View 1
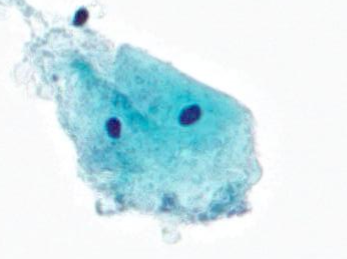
Papanicolaou-stained cervical cytology.
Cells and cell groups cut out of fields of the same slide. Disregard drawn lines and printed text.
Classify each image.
Seen here: intermediate squamous cell(s) (category: normal cellular component).
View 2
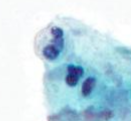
The finding here is neutrophil(s).
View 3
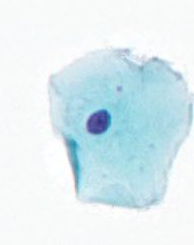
Read as intermediate squamous cell(s).
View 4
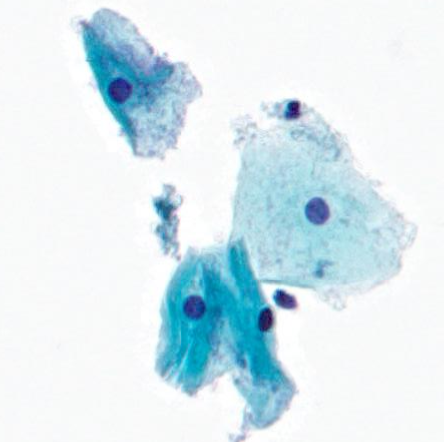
Read as intermediate squamous cell(s).